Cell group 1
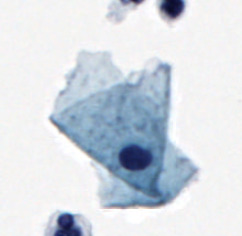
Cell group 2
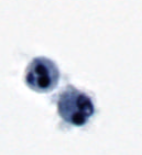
Cervical Pap test under the microscope.
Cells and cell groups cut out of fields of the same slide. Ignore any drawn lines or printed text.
{"cell_group_1": "Gardnerella vaginalis", "cell_group_2": "neutrophil(s)"}